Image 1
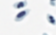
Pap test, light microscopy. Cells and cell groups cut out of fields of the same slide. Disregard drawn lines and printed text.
Interpretation: endocervical glandular cell(s).
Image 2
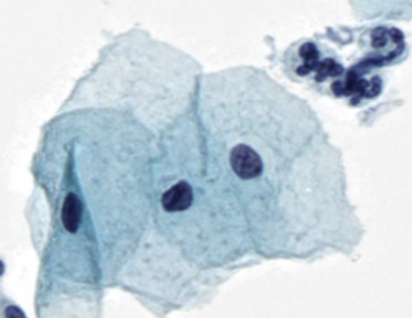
Interpretation: intermediate squamous cell(s).
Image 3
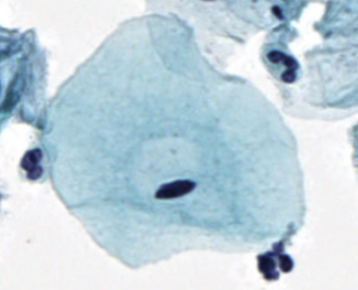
This shows superficial squamous cell(s).
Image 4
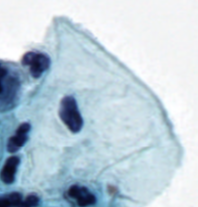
Superficial squamous cell(s).
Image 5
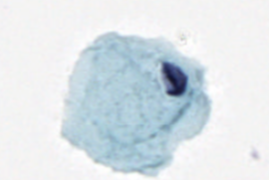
Seen here: intermediate squamous cell(s) (category: normal cellular component).
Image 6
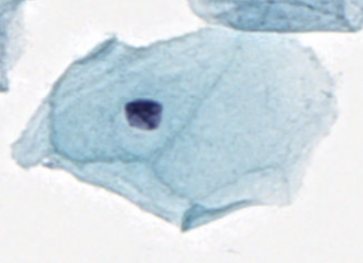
Interpretation: intermediate squamous cell(s).